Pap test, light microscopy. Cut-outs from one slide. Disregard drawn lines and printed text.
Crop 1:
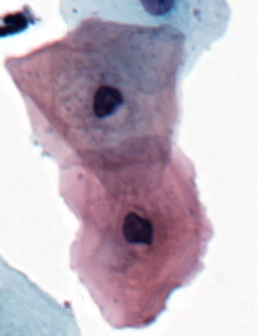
Superficial squamous cell(s). Category: normal cellular component.
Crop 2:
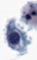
High-grade squamous intraepithelial lesion (HSIL).
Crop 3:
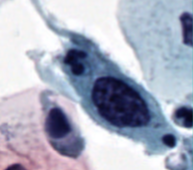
Interpretation: high-grade squamous intraepithelial lesion (HSIL).